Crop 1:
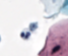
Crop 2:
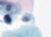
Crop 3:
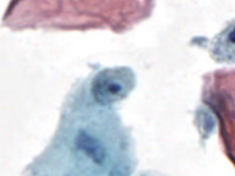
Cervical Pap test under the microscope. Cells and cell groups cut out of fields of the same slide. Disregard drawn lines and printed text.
Crop 1: Trichomonas vaginalis
Crop 2: Trichomonas vaginalis
Crop 3: Trichomonas vaginalis